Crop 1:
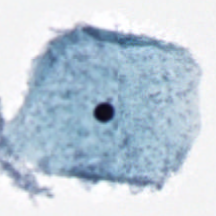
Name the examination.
Cervical cytology, Papanicolaou stain.
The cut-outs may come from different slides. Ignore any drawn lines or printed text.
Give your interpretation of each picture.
The finding here is superficial squamous cell(s).
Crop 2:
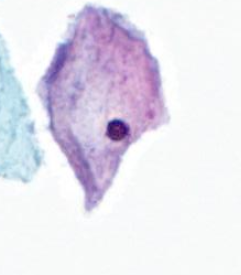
Interpretation: superficial squamous cell(s).
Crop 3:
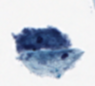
Read as Gardnerella vaginalis (shift in flora suggestive of bacterial vaginosis).
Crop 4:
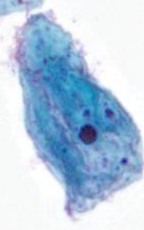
Interpretation: superficial squamous cell(s).